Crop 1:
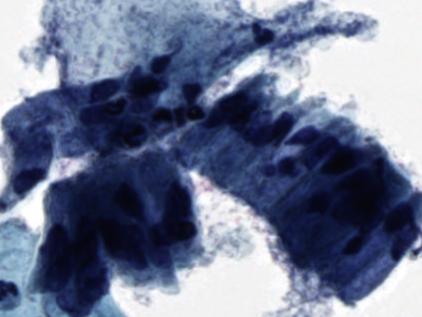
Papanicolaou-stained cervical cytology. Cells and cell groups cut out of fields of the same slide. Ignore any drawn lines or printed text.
Endocervical cell(s).
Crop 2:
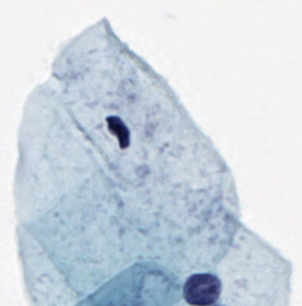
Seen here: superficial squamous cell(s) (category: normal cellular component).